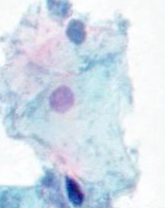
Gynecologic cytology (Pap test).
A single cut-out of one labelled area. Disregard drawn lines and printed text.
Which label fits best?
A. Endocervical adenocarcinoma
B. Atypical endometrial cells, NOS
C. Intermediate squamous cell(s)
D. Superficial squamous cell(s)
C. Intermediate squamous cell(s)